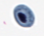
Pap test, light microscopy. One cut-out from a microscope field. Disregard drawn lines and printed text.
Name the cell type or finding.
Seen here: atypical squamous cells, cannot exclude HSIL (ASC-H) (category: epithelial cell abnormality, squamous).